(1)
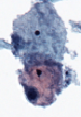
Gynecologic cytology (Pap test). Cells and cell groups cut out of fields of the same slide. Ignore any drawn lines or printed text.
Seen here: Gardnerella vaginalis (shift in flora suggestive of bacterial vaginosis) (category: organism).
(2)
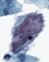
The finding here is Gardnerella vaginalis (shift in flora suggestive of bacterial vaginosis).
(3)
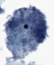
Gardnerella vaginalis (shift in flora suggestive of bacterial vaginosis). Category: organism.
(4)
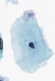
Interpretation: intermediate squamous cell(s).
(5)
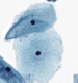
Seen here: superficial squamous cell(s) (category: normal cellular component).
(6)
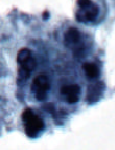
The finding here is histiocyte(s).